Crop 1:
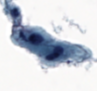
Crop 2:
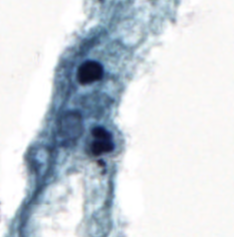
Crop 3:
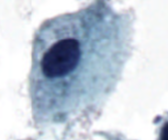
Cervical Pap test under the microscope.
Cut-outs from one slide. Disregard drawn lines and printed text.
Crop 1: intermediate squamous cell(s)
Crop 2: superficial squamous cell(s)
Crop 3: intermediate squamous cell(s)